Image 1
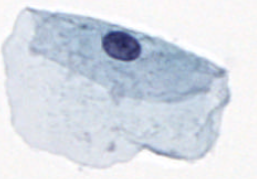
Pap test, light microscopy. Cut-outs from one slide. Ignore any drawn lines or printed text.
Finding: intermediate squamous cell(s)
Category: normal cellular component
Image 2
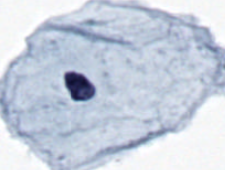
Finding: intermediate squamous cell(s)
Category: normal cellular component
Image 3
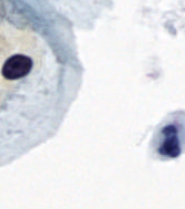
Finding: intermediate squamous cell(s)
Category: normal cellular component
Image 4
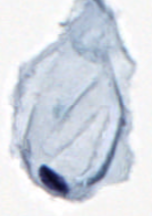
Finding: superficial squamous cell(s)
Category: normal cellular component